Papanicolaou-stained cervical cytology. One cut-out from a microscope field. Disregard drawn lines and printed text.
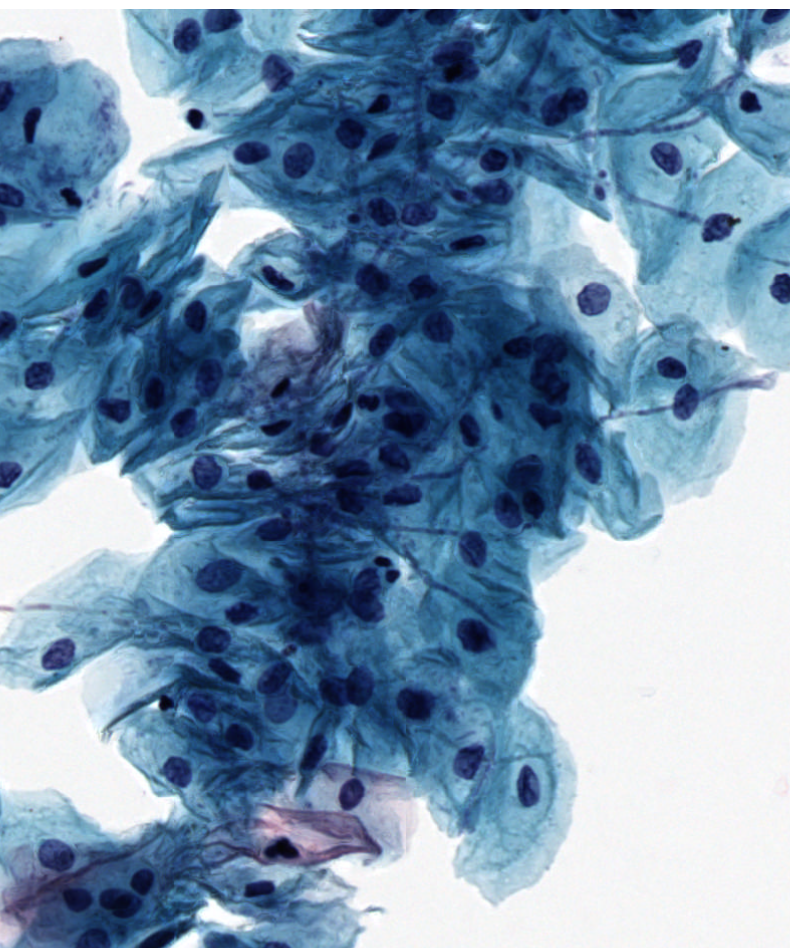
Finding: fungal organisms morphologically consistent with Candida spp.
Category: organism